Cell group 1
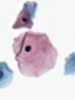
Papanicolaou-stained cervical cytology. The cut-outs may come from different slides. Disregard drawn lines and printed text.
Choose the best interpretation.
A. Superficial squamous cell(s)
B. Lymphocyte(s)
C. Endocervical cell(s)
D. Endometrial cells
A. Superficial squamous cell(s)
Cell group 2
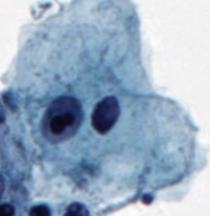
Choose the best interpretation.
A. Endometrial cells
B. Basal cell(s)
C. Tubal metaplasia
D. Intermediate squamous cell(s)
D. Intermediate squamous cell(s)
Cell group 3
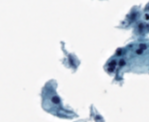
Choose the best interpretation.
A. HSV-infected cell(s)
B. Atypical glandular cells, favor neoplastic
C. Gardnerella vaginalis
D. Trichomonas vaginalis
D. Trichomonas vaginalis